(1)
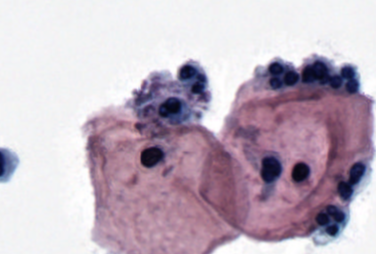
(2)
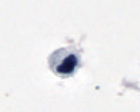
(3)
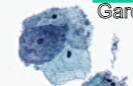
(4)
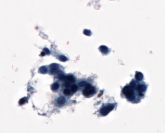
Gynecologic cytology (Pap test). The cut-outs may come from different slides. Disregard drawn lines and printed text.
Image 1: superficial squamous cell(s)
Image 2: polymorphonuclear neutrophil(s)
Image 3: shift in flora suggestive of bacterial vaginosis
Image 4: atypical squamous cells, cannot exclude HSIL (ASC-H)